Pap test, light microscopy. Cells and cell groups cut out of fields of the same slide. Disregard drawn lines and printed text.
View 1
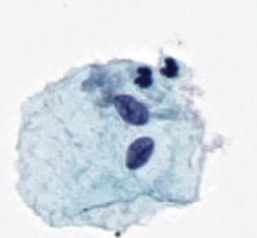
Intermediate squamous cell(s).
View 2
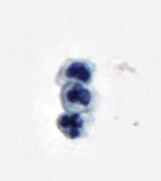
Neutrophil(s).
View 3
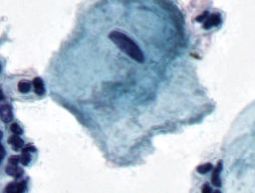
The finding here is intermediate squamous cell(s).
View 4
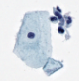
Interpretation: intermediate squamous cell(s).